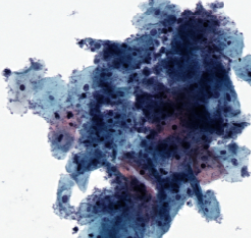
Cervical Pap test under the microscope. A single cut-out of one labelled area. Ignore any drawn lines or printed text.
Seen here: shift in flora suggestive of bacterial vaginosis (category: organism).